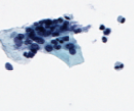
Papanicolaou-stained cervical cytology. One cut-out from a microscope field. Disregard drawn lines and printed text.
Finding: polymorphonuclear neutrophil(s)